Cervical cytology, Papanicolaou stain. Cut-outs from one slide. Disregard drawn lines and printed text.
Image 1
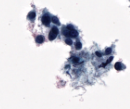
Finding: ASC-H
Category: epithelial cell abnormality, squamous
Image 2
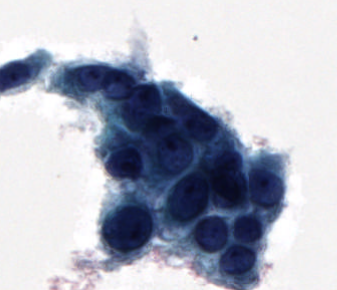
Finding: squamous cell carcinoma (SCC)
Category: epithelial cell abnormality, squamous
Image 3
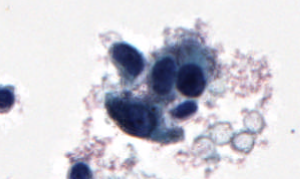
Finding: high-grade squamous intraepithelial lesion (HSIL)
Category: epithelial cell abnormality, squamous